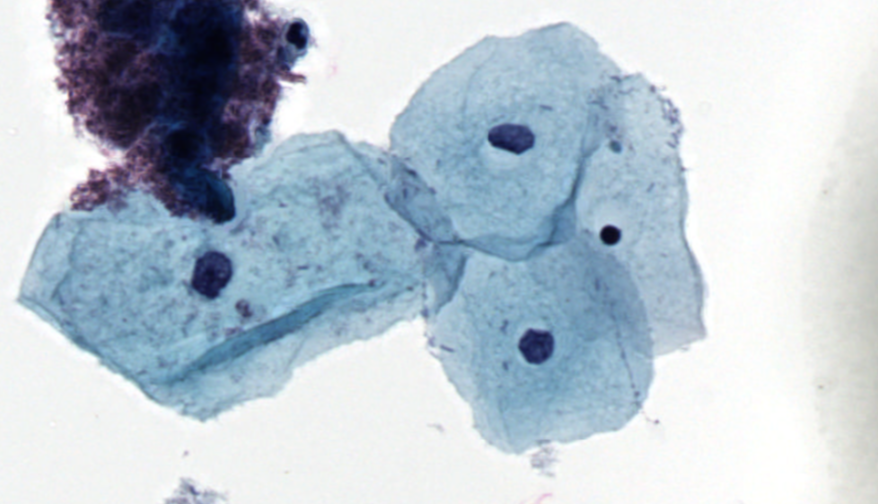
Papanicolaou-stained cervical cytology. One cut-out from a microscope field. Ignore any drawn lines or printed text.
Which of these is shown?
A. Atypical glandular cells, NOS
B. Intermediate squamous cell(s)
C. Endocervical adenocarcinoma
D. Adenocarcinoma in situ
B. Intermediate squamous cell(s)